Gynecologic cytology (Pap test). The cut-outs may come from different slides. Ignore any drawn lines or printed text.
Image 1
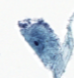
{"finding": "Gardnerella vaginalis", "category": "organism"}
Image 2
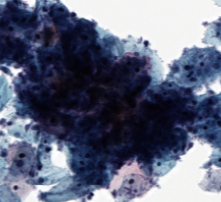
{"finding": "Gardnerella vaginalis", "category": "organism"}
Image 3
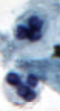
{"finding": "neutrophil(s)"}
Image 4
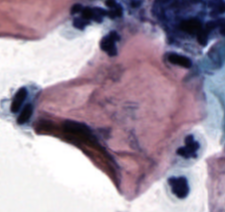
{"finding": "superficial squamous cell(s)", "category": "normal cellular component"}